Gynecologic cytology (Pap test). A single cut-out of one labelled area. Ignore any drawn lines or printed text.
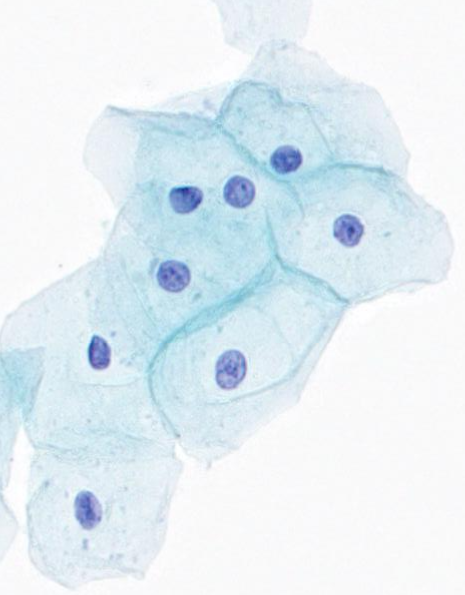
This shows intermediate squamous cell(s).